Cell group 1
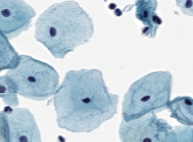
Cervical Pap test under the microscope.
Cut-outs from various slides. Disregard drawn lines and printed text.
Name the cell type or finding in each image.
Seen here: intermediate squamous cell(s) (category: normal cellular component).
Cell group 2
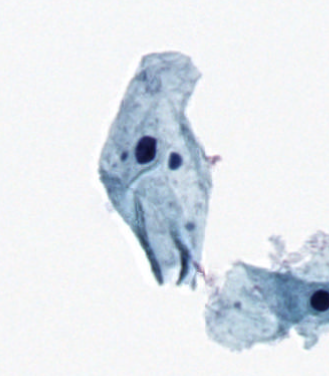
The finding here is intermediate squamous cell(s).
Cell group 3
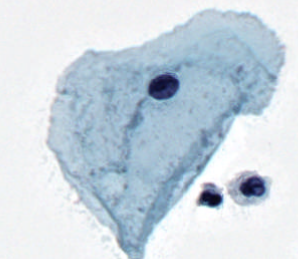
Seen here: superficial squamous cell(s) (category: normal cellular component).
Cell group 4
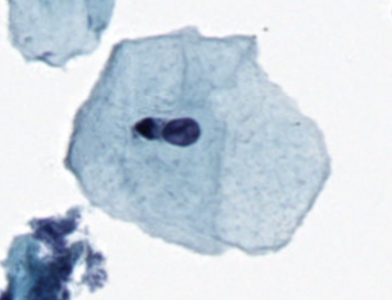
Interpretation: intermediate squamous cell(s).
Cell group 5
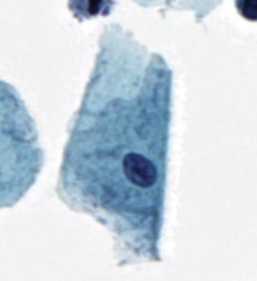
The finding here is intermediate squamous cell(s).
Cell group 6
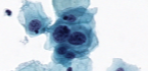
This shows ASC-H.